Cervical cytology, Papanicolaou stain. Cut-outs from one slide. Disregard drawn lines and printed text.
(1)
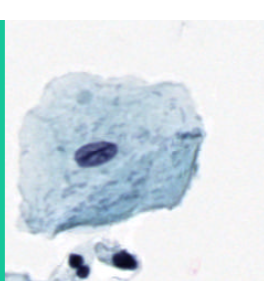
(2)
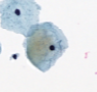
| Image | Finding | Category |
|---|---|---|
| 1 | intermediate squamous cell(s) | normal cellular component |
| 2 | pregnancy-associated change | non-neoplastic finding |